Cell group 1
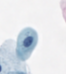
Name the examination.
Gynecologic cytology (Pap test).
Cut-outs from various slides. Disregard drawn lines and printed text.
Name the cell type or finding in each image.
Seen here: parabasal cell(s) (category: normal cellular component).
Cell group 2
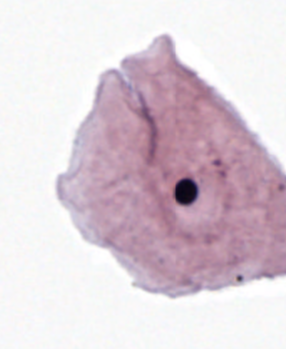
Interpretation: superficial squamous cell(s).
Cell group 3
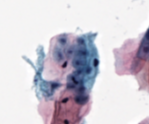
Trichomonas vaginalis. Category: organism.